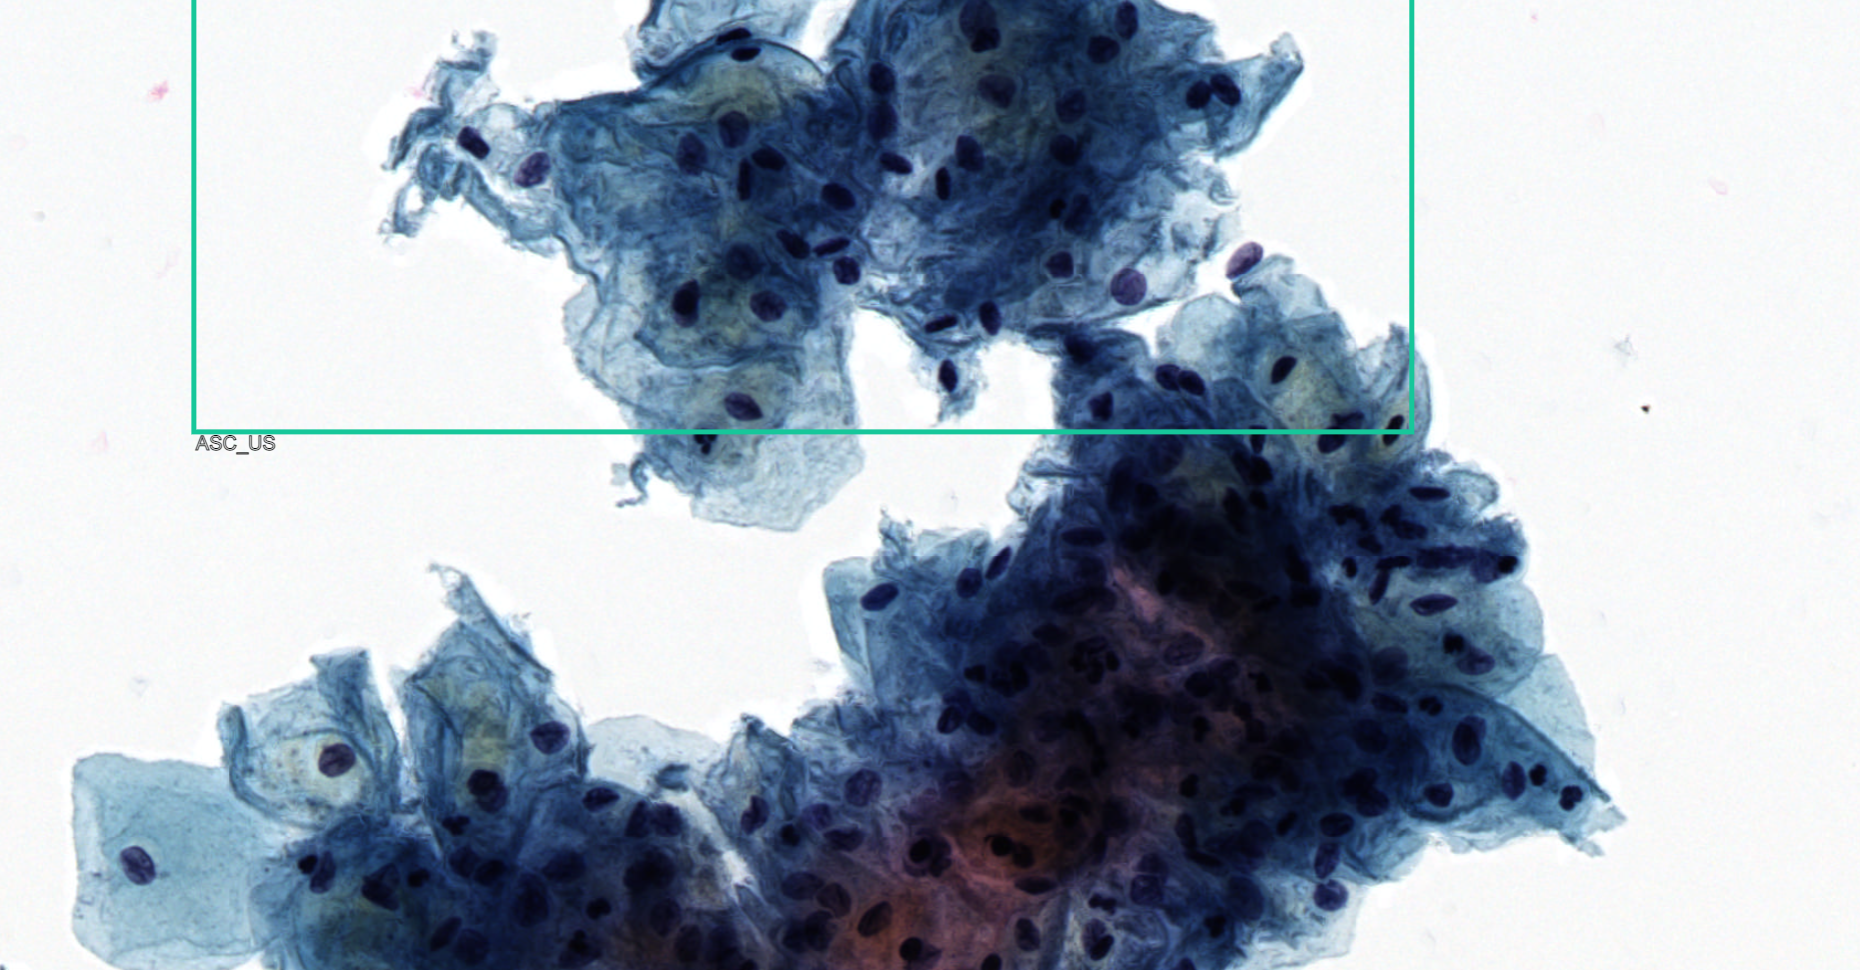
Cervical Pap test under the microscope.
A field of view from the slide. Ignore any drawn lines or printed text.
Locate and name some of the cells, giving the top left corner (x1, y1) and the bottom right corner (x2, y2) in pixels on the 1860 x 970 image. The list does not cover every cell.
1. Intermediate squamous cell(s): x1=109, y1=522, x2=937, y2=970
2. Intermediate squamous cell(s): x1=194, y1=0, x2=1412, y2=432